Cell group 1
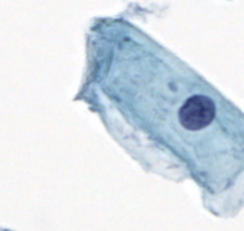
Cervical cytology, Papanicolaou stain.
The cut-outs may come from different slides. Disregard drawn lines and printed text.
Seen here: intermediate squamous cell(s) (category: normal cellular component).
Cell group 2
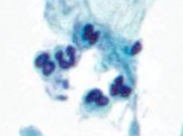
Read as neutrophil(s).
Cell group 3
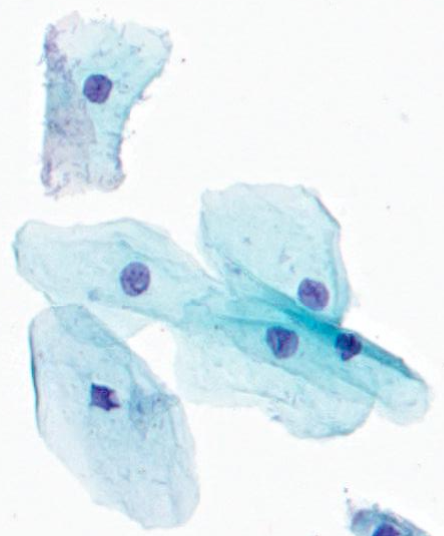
Seen here: intermediate squamous cell(s) (category: normal cellular component).
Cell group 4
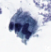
Interpretation: endocervical cell(s).